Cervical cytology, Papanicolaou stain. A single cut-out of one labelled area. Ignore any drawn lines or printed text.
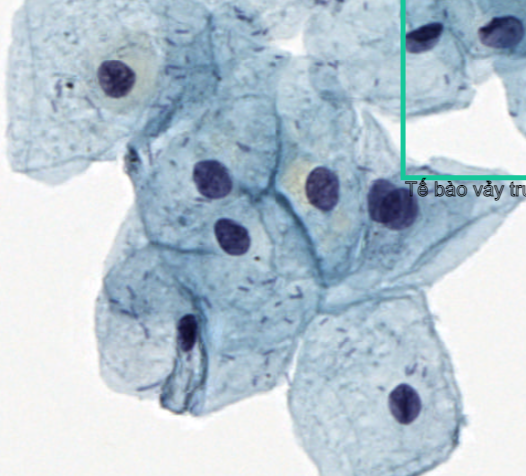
The finding here is intermediate squamous cell(s).